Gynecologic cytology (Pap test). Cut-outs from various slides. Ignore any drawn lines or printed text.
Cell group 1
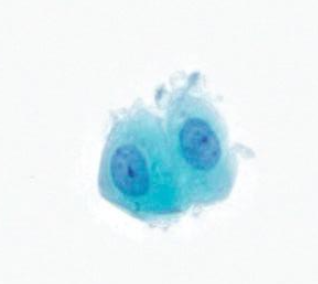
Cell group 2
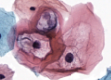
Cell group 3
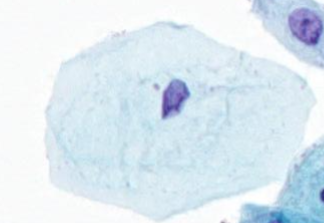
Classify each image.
Cell group 1: squamous metaplasia
Cell group 2: LSIL
Cell group 3: intermediate squamous cell(s)